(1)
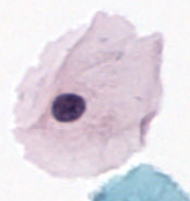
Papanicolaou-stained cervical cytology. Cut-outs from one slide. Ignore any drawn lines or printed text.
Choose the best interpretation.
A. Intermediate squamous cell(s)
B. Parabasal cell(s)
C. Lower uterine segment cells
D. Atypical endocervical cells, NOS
A. Intermediate squamous cell(s)
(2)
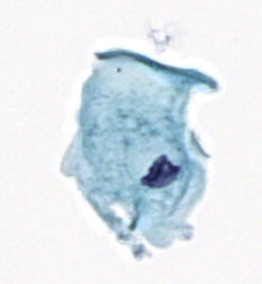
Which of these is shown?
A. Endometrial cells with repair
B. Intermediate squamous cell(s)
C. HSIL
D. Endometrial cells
B. Intermediate squamous cell(s)
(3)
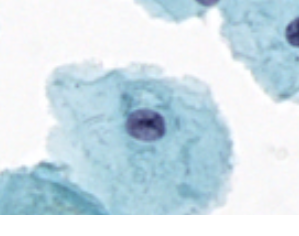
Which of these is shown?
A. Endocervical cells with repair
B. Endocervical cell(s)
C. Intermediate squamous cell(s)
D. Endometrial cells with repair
C. Intermediate squamous cell(s)